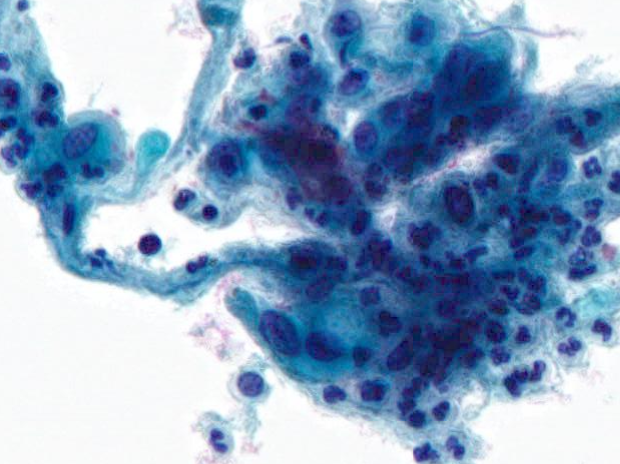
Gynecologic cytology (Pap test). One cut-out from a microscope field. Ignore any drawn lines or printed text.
Finding: high-grade squamous intraepithelial lesion (HSIL)
Category: epithelial cell abnormality, squamous